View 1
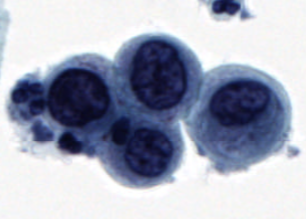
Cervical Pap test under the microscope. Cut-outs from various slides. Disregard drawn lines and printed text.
{"finding": "HSIL", "category": "epithelial cell abnormality, squamous"}
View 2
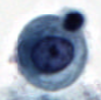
{"finding": "basal cell(s)", "category": "normal cellular component"}
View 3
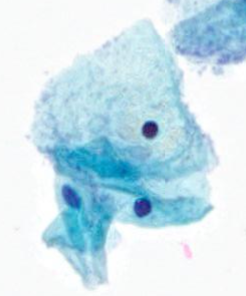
{"finding": "intermediate squamous cell(s)", "category": "normal cellular component"}
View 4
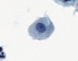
{"finding": "squamous metaplasia", "category": "non-neoplastic finding"}
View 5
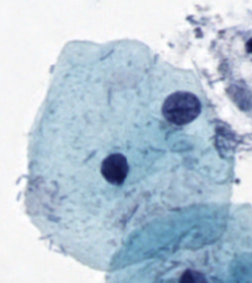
{"finding": "intermediate squamous cell(s)", "category": "normal cellular component"}